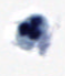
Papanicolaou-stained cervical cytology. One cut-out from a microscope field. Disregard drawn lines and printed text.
This shows polymorphonuclear neutrophil(s).